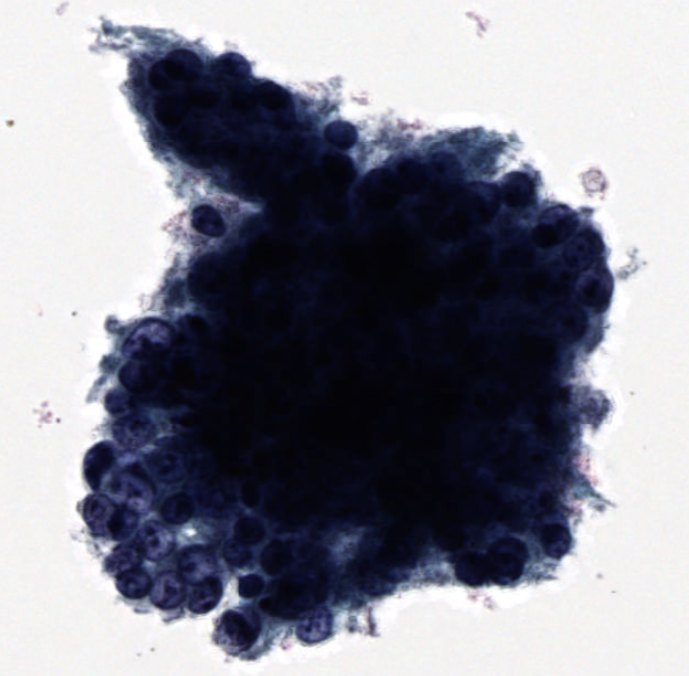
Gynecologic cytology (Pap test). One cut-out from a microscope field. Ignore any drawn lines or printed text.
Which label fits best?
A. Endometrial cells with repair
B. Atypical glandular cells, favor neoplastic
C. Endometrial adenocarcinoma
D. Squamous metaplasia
C. Endometrial adenocarcinoma